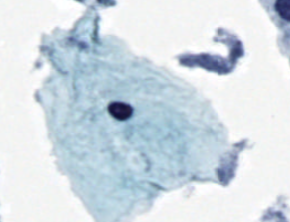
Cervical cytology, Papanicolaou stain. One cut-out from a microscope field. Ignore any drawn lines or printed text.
Interpretation: superficial squamous cell(s).